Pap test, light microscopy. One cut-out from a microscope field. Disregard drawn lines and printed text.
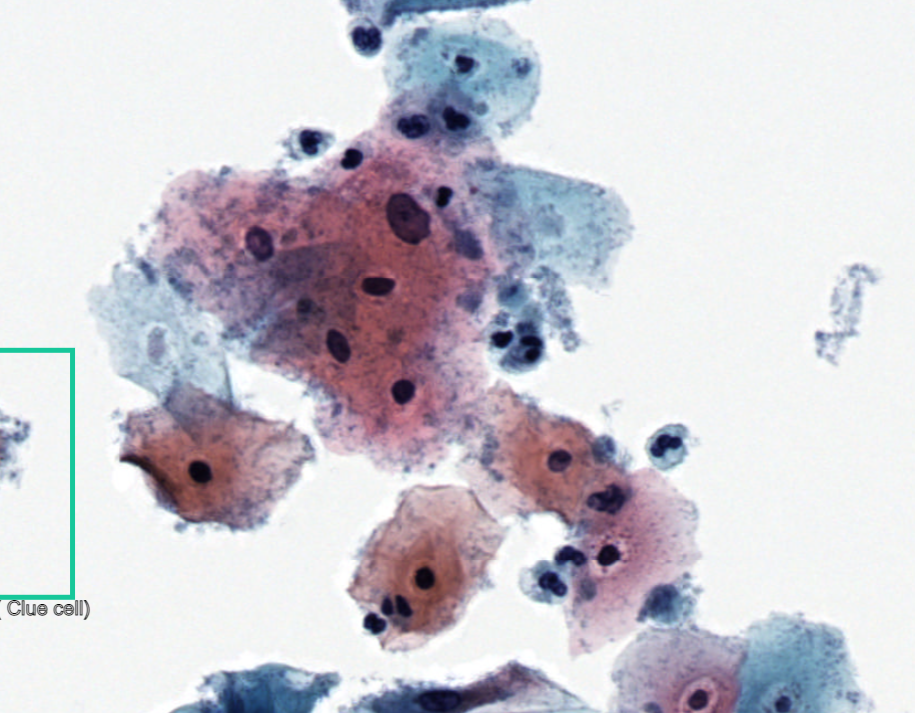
{"finding": "Gardnerella vaginalis", "category": "organism"}